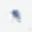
Gynecologic cytology (Pap test).
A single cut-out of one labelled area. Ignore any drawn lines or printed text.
{"finding": "Trichomonas vaginalis", "category": "organism"}